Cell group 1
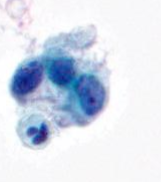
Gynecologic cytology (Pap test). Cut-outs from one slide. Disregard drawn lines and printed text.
{"finding": "HSIL", "category": "epithelial cell abnormality, squamous"}
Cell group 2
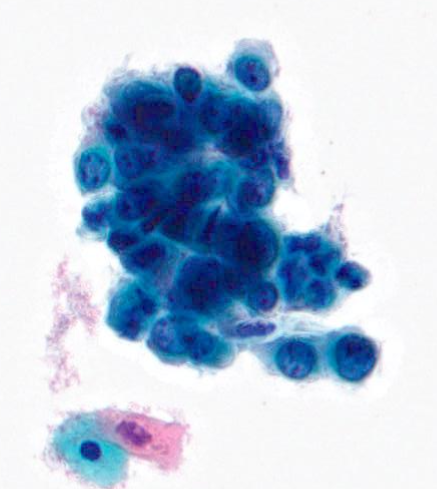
{"finding": "HSIL", "category": "epithelial cell abnormality, squamous"}
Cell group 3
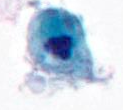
{"finding": "LSIL", "category": "epithelial cell abnormality, squamous"}
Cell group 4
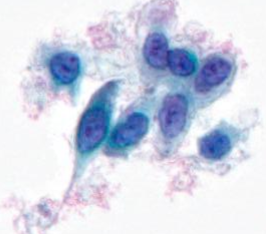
{"finding": "HSIL", "category": "epithelial cell abnormality, squamous"}
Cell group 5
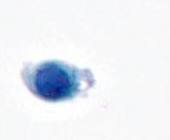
{"finding": "HSIL", "category": "epithelial cell abnormality, squamous"}